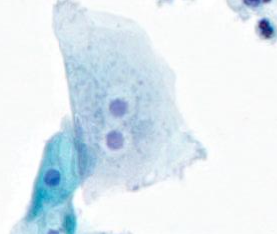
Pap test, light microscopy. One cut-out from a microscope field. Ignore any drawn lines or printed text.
Interpretation: squamous cell(s) with a perinuclear halo.